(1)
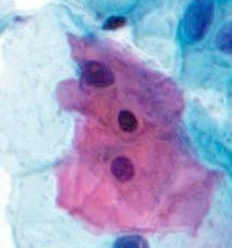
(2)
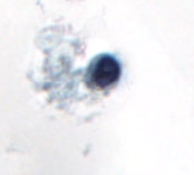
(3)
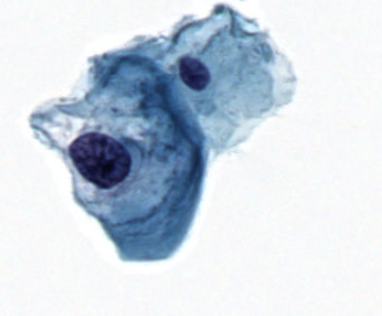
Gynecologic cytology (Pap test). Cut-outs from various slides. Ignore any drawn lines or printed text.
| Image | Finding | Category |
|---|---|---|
| 1 | superficial squamous cell(s) | normal cellular component |
| 2 | lymphocyte(s) | - |
| 3 | low-grade squamous intraepithelial lesion (LSIL) | epithelial cell abnormality, squamous |